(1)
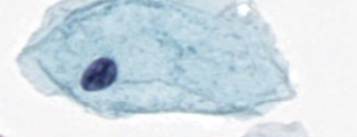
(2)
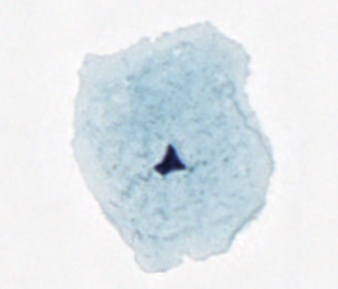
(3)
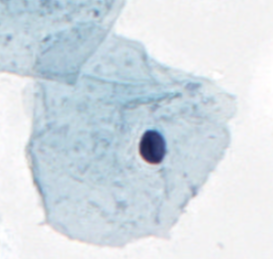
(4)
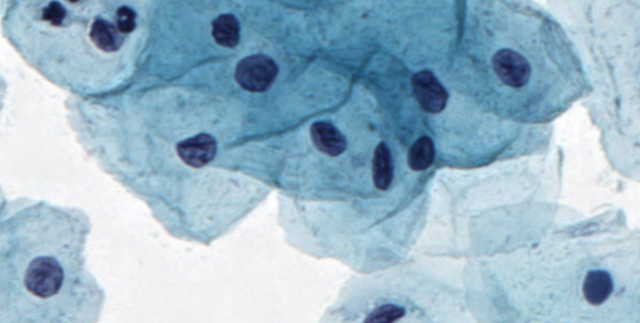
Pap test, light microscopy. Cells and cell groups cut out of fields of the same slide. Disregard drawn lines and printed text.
Image 1: intermediate squamous cell(s)
Image 2: superficial squamous cell(s)
Image 3: intermediate squamous cell(s)
Image 4: intermediate squamous cell(s)